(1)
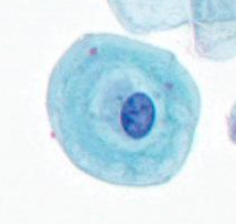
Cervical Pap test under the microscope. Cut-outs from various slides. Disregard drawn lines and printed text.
Interpretation: parabasal cell(s).
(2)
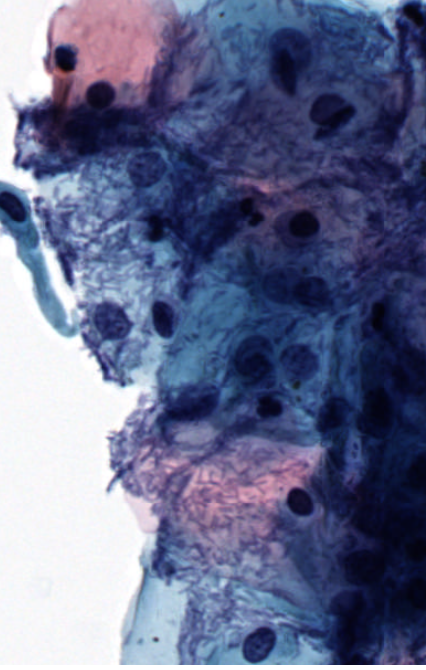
Interpretation: intermediate squamous cell(s).
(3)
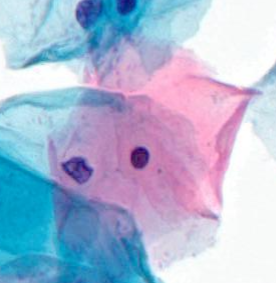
The finding here is superficial squamous cell(s).
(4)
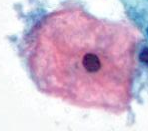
Superficial squamous cell(s). Category: normal cellular component.
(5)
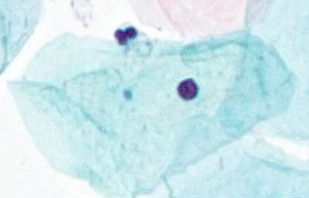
This shows superficial squamous cell(s).